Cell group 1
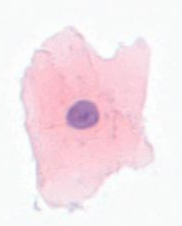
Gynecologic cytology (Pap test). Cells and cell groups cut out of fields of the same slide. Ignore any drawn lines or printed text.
The finding here is intermediate squamous cell(s).
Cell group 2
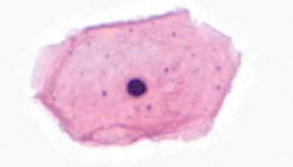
The finding here is superficial squamous cell(s).
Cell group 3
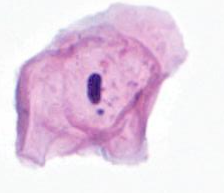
The finding here is superficial squamous cell(s).